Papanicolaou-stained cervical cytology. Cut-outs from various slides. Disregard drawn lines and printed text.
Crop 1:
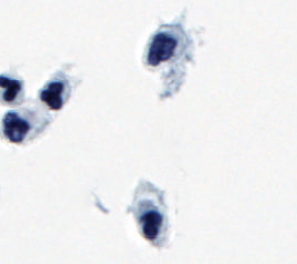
This shows neutrophil(s).
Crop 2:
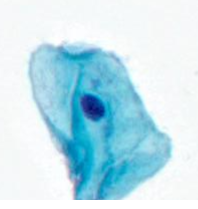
This shows intermediate squamous cell(s).
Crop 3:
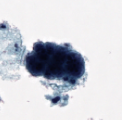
Read as atypical glandular cells, favor neoplastic (AGC-FN).
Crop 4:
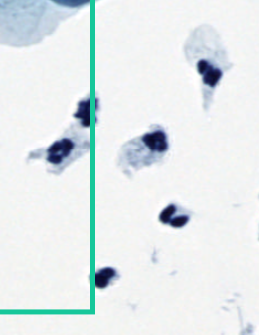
The finding here is neutrophil(s).
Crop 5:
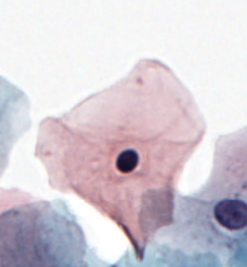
The finding here is superficial squamous cell(s).